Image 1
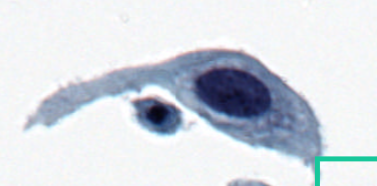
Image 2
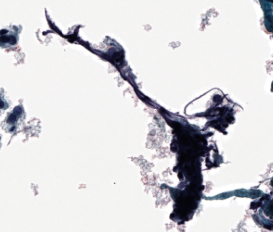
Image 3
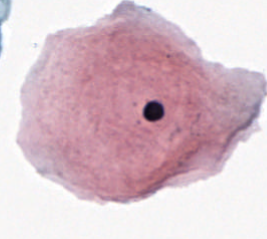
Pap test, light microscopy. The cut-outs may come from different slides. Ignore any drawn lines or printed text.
Image 1: ASC-H
Image 2: high-grade squamous intraepithelial lesion (HSIL)
Image 3: superficial squamous cell(s)